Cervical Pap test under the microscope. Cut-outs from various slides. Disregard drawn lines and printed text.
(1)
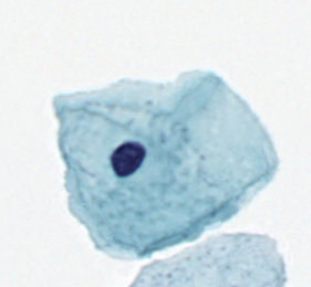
Finding: intermediate squamous cell(s)
Category: normal cellular component
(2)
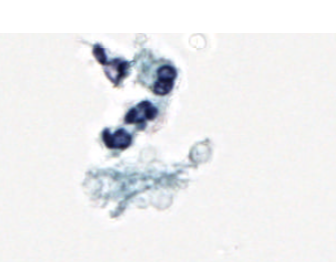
Finding: neutrophil(s)
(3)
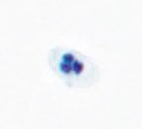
Finding: neutrophil(s)
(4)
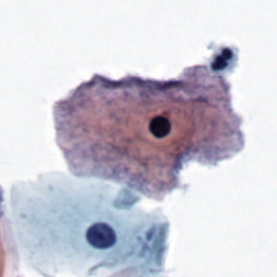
Finding: superficial squamous cell(s)
Category: normal cellular component
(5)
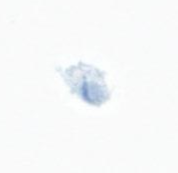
Finding: Trichomonas vaginalis
Category: organism
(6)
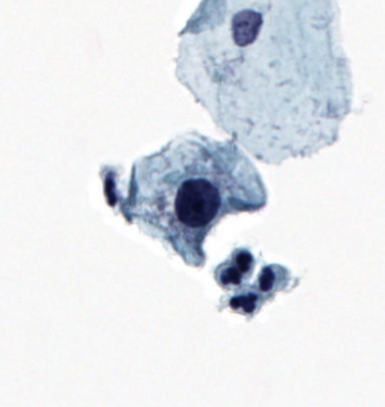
Finding: low-grade squamous intraepithelial lesion (LSIL)
Category: epithelial cell abnormality, squamous